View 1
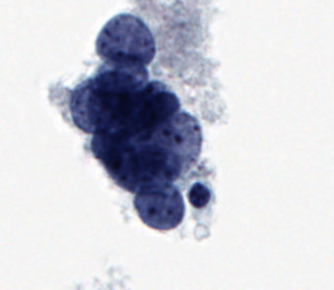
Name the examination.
Gynecologic cytology (Pap test).
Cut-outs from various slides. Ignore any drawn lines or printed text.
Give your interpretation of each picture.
Read as endometrial cells.
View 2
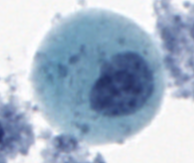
Squamous cell(s) with repair. Category: non-neoplastic finding.
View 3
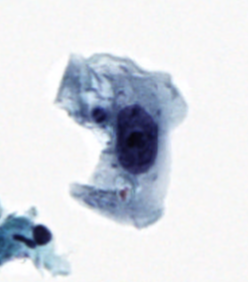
Seen here: LSIL (category: epithelial cell abnormality, squamous).